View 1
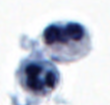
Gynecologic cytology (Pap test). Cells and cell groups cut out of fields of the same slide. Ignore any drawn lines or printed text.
Polymorphonuclear neutrophil(s).
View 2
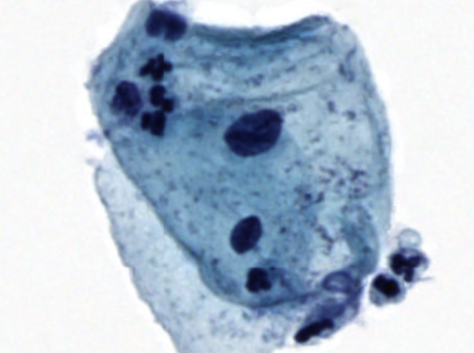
The finding here is intermediate squamous cell(s).
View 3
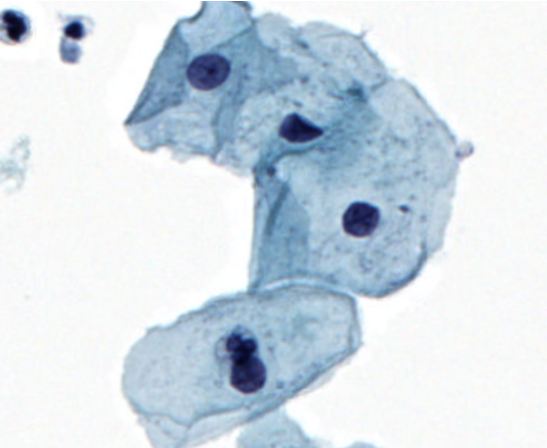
The finding here is intermediate squamous cell(s).
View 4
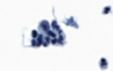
Read as polymorphonuclear neutrophil(s).